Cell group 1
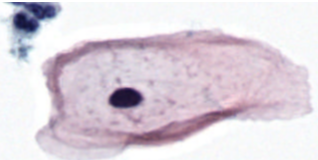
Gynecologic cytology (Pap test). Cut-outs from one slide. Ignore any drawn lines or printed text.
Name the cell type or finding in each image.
Interpretation: ASC-US.
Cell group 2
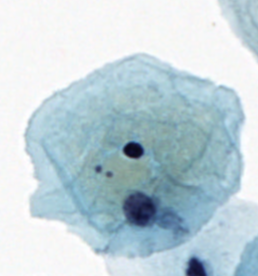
Superficial squamous cell(s).
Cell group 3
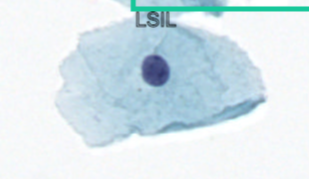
Intermediate squamous cell(s).
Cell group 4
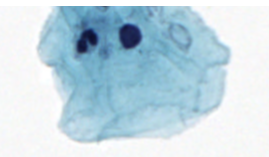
Superficial squamous cell(s). Category: normal cellular component.
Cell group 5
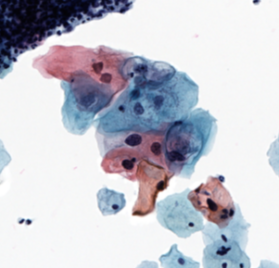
The finding here is LSIL.
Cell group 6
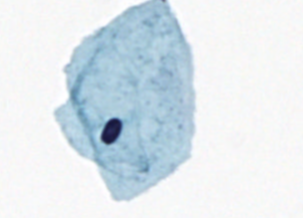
Interpretation: superficial squamous cell(s).